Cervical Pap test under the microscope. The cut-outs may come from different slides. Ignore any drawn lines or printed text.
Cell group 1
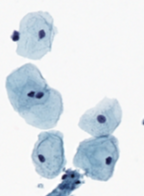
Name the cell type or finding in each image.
Seen here: superficial squamous cell(s) (category: normal cellular component).
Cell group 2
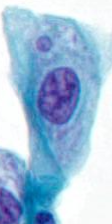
Seen here: low-grade squamous intraepithelial lesion (LSIL) (category: epithelial cell abnormality, squamous).